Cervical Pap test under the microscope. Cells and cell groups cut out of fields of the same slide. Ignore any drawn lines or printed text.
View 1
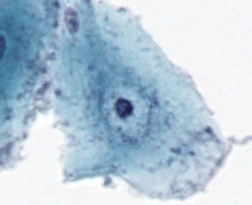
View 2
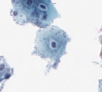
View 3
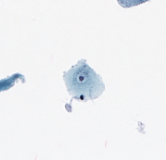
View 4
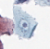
View 1: squamous cell(s) with a perinuclear halo
View 2: squamous cell(s) with a perinuclear halo
View 3: squamous cell(s) with a perinuclear halo
View 4: squamous cell(s) with a perinuclear halo